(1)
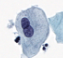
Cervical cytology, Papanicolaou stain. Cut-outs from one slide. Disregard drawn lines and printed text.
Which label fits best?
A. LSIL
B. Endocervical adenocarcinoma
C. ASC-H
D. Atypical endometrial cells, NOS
A. LSIL
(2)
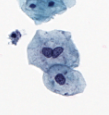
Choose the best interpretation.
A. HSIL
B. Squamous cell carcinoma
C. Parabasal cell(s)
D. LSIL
D. LSIL
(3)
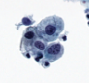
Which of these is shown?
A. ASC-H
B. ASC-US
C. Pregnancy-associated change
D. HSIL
A. ASC-H